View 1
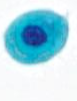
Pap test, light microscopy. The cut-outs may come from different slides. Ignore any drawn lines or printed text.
The finding here is squamous metaplasia.
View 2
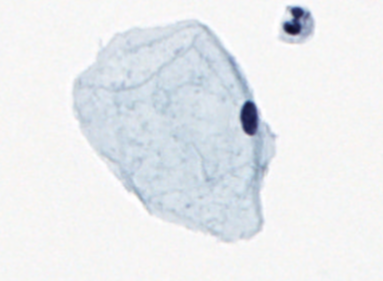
Superficial squamous cell(s).
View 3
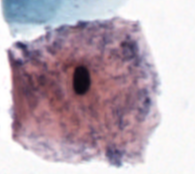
The finding here is superficial squamous cell(s).
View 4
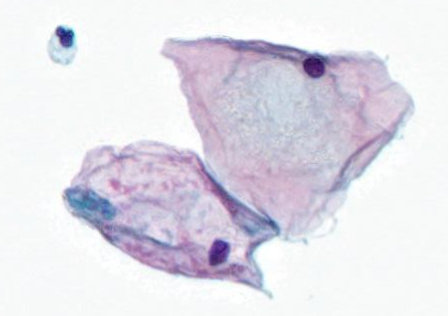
Interpretation: superficial squamous cell(s).
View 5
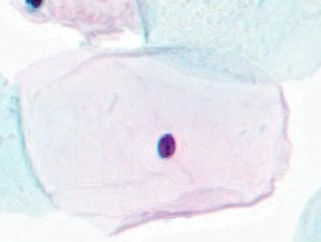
Seen here: intermediate squamous cell(s) (category: normal cellular component).